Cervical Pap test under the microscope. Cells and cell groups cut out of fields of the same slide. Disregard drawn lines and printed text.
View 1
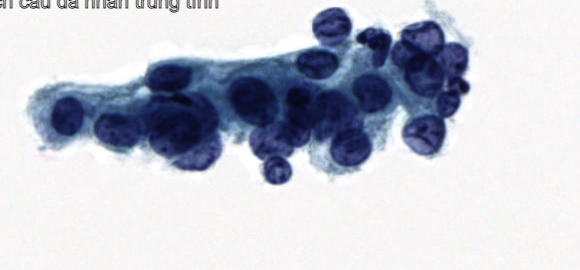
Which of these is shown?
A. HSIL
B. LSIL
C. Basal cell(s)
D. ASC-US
A. HSIL
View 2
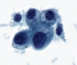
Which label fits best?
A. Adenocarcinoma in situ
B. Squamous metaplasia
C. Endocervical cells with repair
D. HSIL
D. HSIL